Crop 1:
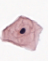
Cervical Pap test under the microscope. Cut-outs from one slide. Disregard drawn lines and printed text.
Seen here: superficial squamous cell(s) (category: normal cellular component).
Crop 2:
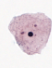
Superficial squamous cell(s).
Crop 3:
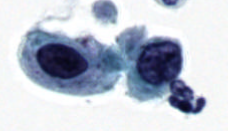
Read as high-grade squamous intraepithelial lesion (HSIL).
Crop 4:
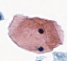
This shows superficial squamous cell(s).
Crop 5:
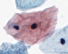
Interpretation: superficial squamous cell(s).